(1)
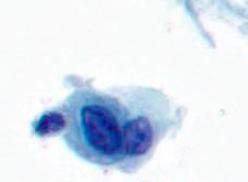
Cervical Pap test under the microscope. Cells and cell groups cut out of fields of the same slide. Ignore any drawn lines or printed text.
Interpretation: high-grade squamous intraepithelial lesion (HSIL).
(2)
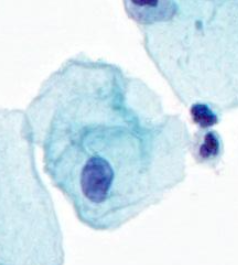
Read as intermediate squamous cell(s).
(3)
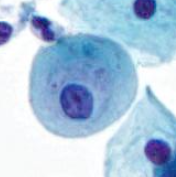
Squamous metaplasia.